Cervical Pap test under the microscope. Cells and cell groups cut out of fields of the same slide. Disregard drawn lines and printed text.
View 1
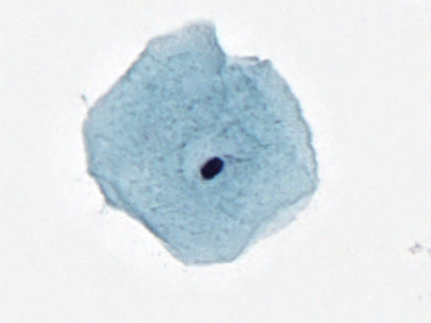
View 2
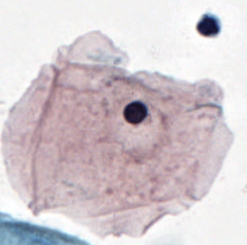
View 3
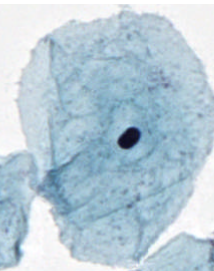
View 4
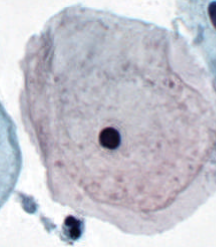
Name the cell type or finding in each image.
View 1: superficial squamous cell(s)
View 2: superficial squamous cell(s)
View 3: superficial squamous cell(s)
View 4: superficial squamous cell(s)